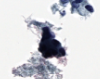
Cervical Pap test under the microscope.
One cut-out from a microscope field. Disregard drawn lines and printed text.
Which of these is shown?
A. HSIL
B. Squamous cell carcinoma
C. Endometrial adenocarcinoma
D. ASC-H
A. HSIL